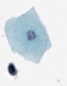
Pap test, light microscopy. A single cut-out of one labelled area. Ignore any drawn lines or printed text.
Finding: intermediate squamous cell(s)
Category: normal cellular component